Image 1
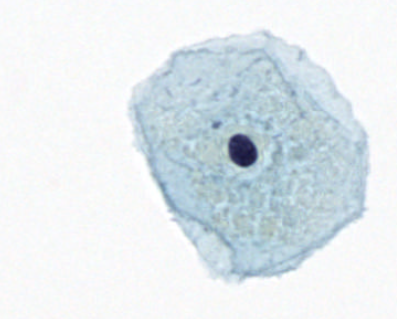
Cervical cytology, Papanicolaou stain.
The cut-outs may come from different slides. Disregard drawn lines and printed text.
Seen here: superficial squamous cell(s) (category: normal cellular component).
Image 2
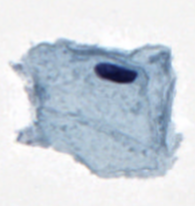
Read as intermediate squamous cell(s).
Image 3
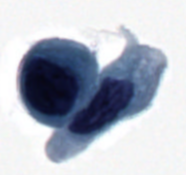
Seen here: high-grade squamous intraepithelial lesion (HSIL) (category: epithelial cell abnormality, squamous).
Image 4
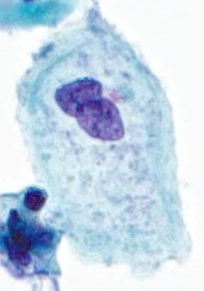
Interpretation: LSIL.